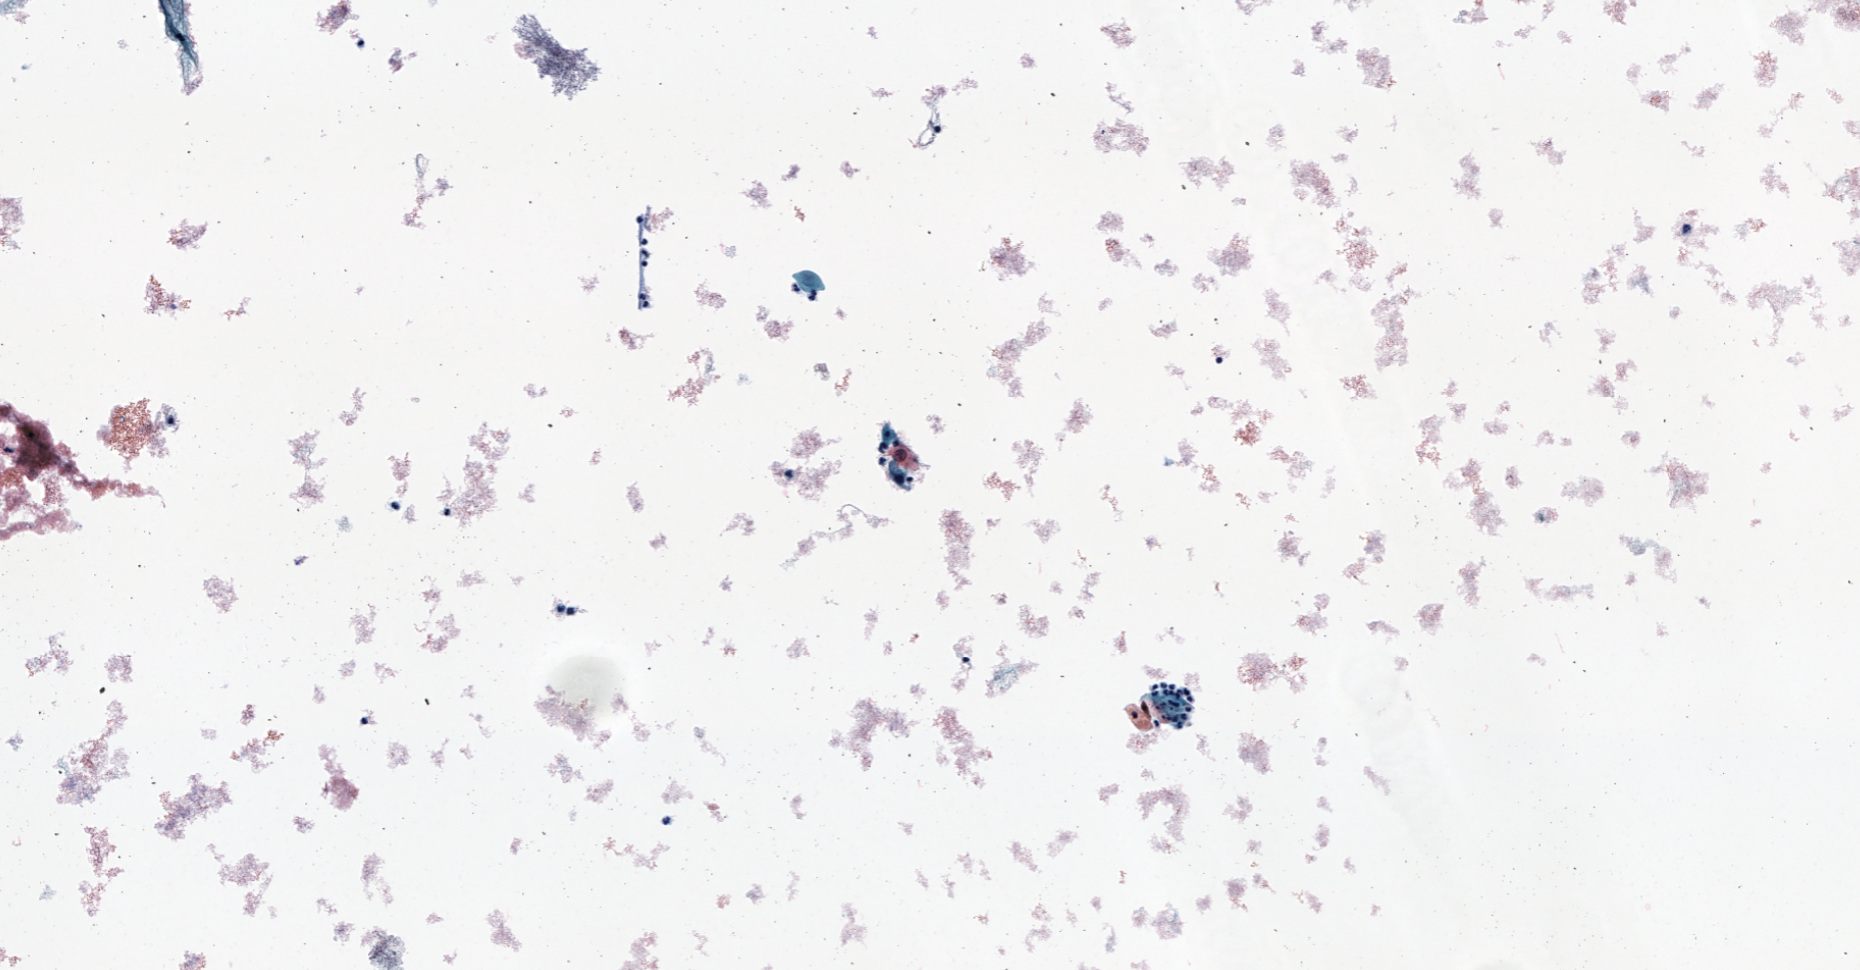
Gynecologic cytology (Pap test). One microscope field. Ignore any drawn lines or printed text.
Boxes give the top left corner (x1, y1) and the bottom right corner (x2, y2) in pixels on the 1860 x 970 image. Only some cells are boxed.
1. Squamous cell carcinoma (SCC): x1=821, y1=396, x2=1036, y2=563
2. Lymphocyte(s): x1=1191, y1=331, x2=1235, y2=383